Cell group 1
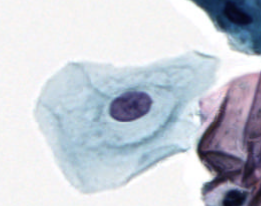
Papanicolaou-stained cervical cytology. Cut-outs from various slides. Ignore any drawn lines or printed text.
{"finding": "intermediate squamous cell(s)", "category": "normal cellular component"}
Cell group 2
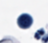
{"finding": "ASC-H", "category": "epithelial cell abnormality, squamous"}
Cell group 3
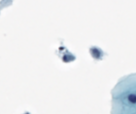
{"finding": "Trichomonas vaginalis", "category": "organism"}
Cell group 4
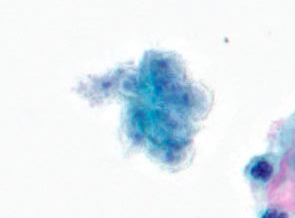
{"finding": "Trichomonas vaginalis", "category": "organism"}
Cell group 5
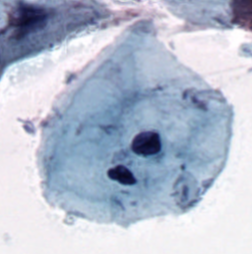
{"finding": "intermediate squamous cell(s)", "category": "normal cellular component"}
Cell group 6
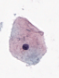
{"finding": "superficial squamous cell(s)", "category": "normal cellular component"}
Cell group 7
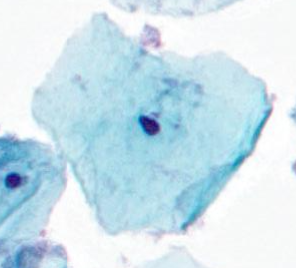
{"finding": "superficial squamous cell(s)", "category": "normal cellular component"}
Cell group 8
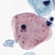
{"finding": "superficial squamous cell(s)", "category": "normal cellular component"}